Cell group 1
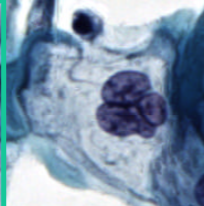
Cervical Pap test under the microscope.
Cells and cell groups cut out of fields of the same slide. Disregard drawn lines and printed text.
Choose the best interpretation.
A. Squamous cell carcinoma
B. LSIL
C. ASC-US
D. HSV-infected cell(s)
B. LSIL
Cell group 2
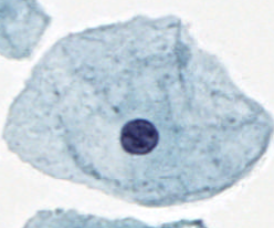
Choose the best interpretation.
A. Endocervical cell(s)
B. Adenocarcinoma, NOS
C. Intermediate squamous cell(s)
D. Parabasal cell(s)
C. Intermediate squamous cell(s)
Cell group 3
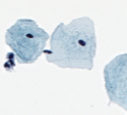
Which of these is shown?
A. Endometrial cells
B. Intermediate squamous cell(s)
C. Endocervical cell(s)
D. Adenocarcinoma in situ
B. Intermediate squamous cell(s)